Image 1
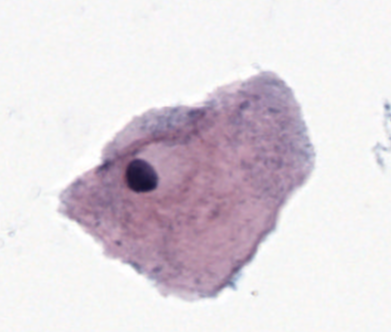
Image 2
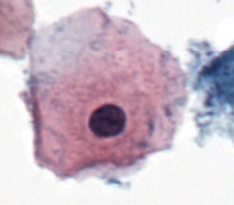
Gynecologic cytology (Pap test).
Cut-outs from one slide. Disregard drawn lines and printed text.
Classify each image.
Image 1: superficial squamous cell(s)
Image 2: superficial squamous cell(s)